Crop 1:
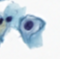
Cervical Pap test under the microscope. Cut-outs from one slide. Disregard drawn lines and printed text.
Finding: low-grade squamous intraepithelial lesion (LSIL)
Category: epithelial cell abnormality, squamous
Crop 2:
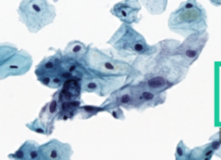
Finding: intermediate squamous cell(s)
Category: normal cellular component